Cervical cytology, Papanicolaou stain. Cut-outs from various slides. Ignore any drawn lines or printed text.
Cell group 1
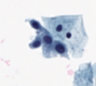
Finding: squamous metaplasia
Category: non-neoplastic finding
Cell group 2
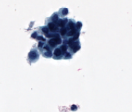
Finding: squamous metaplasia
Category: non-neoplastic finding
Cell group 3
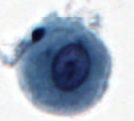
Finding: parabasal cell(s)
Category: normal cellular component
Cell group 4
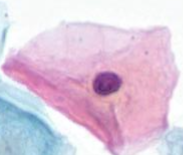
Finding: superficial squamous cell(s)
Category: normal cellular component
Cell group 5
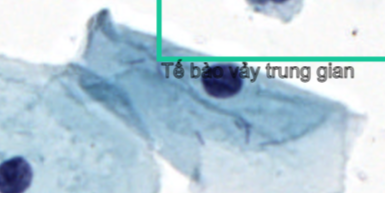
Finding: intermediate squamous cell(s)
Category: normal cellular component
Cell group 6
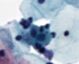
Finding: squamous metaplasia
Category: non-neoplastic finding